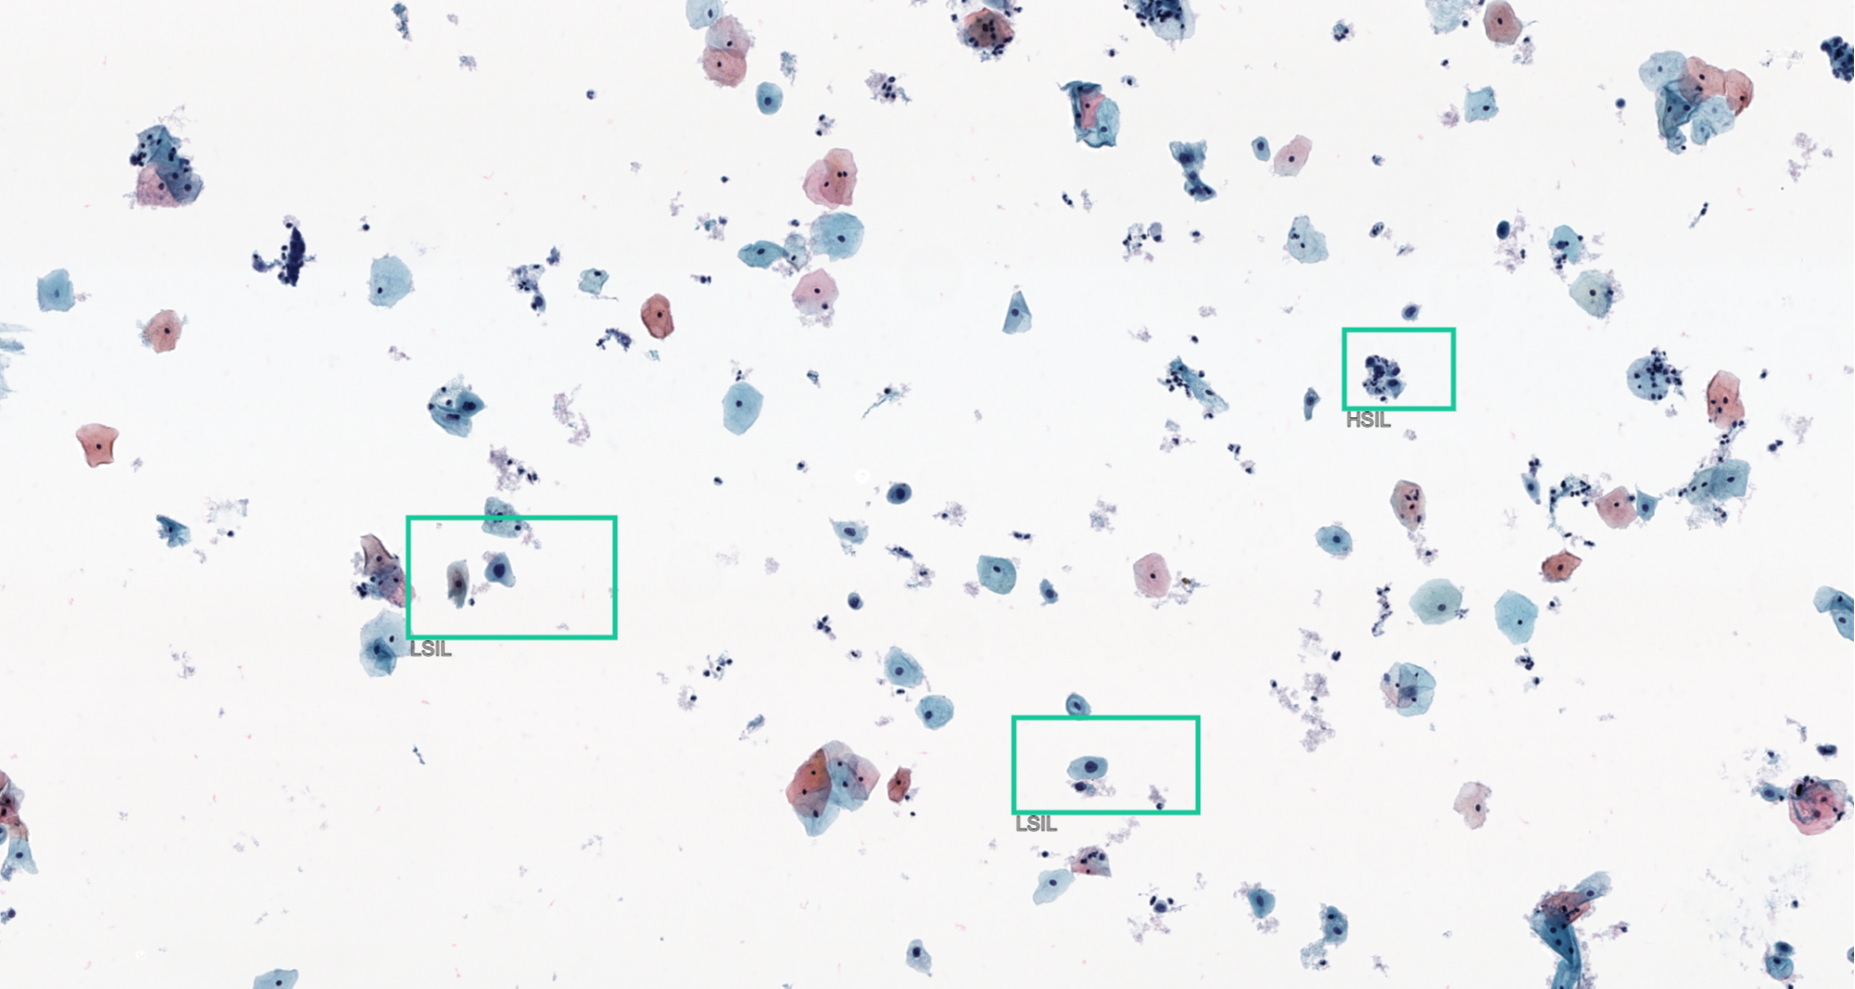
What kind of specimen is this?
Papanicolaou-stained cervical cytology.
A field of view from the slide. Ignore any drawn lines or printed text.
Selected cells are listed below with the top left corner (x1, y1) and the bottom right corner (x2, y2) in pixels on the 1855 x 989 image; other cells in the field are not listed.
- x1=405, y1=366, x2=522, y2=449: low-grade squamous intraepithelial lesion (LSIL)
- x1=409, y1=518, x2=616, y2=638: low-grade squamous intraepithelial lesion (LSIL)
- x1=809, y1=445, x2=999, y2=563: atypical squamous cells of undetermined significance (ASC-US)
- x1=1014, y1=718, x2=1199, y2=813: low-grade squamous intraepithelial lesion (LSIL)
- x1=1119, y1=107, x2=1298, y2=222: intermediate squamous cell(s)
- x1=1345, y1=330, x2=1454, y2=409: low-grade squamous intraepithelial lesion (LSIL)